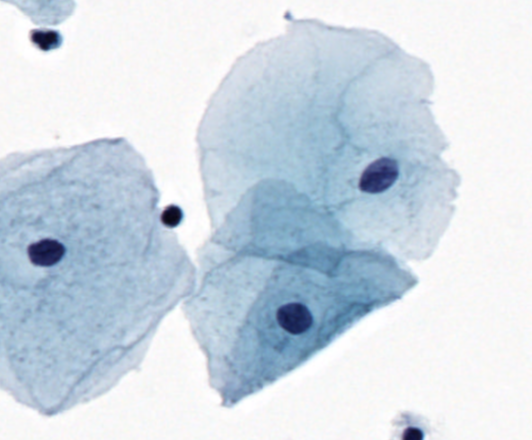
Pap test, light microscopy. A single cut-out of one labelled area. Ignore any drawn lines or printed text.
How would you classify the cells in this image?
Interpretation: intermediate squamous cell(s).